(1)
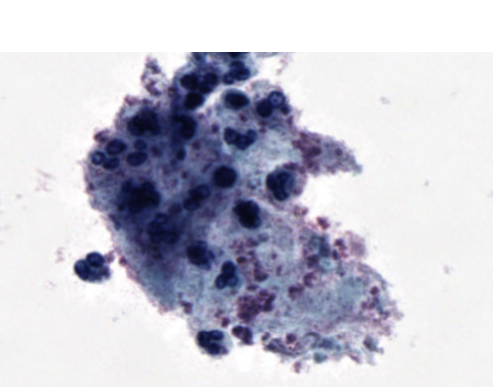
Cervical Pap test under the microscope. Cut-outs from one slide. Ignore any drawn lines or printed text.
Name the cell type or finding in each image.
Read as shift in flora suggestive of bacterial vaginosis.
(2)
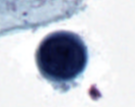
Read as atypical squamous cells, cannot exclude HSIL (ASC-H).
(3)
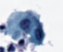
The finding here is squamous metaplasia.
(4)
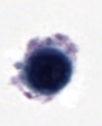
Atypical squamous cells, cannot exclude HSIL (ASC-H).
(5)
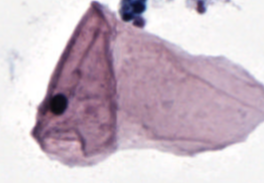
Superficial squamous cell(s).